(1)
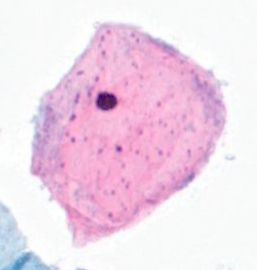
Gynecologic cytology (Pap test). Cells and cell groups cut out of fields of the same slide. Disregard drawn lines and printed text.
Superficial squamous cell(s).
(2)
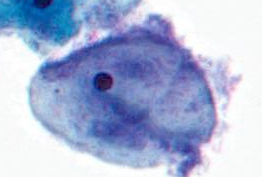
Interpretation: Gardnerella vaginalis (shift in flora suggestive of bacterial vaginosis).
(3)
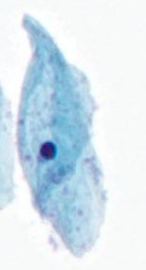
Superficial squamous cell(s).